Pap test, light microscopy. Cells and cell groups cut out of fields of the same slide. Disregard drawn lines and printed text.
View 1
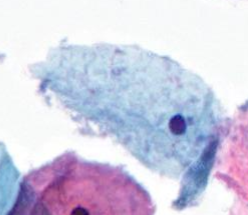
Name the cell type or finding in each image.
Gardnerella vaginalis (shift in flora suggestive of bacterial vaginosis). Category: organism.
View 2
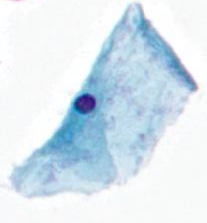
The finding here is superficial squamous cell(s).
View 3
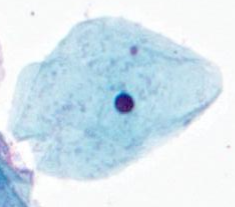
Superficial squamous cell(s).
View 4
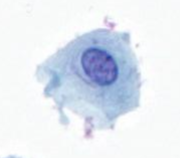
Seen here: squamous metaplasia (category: non-neoplastic finding).
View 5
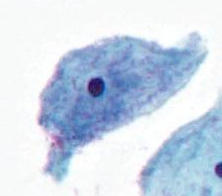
Read as Gardnerella vaginalis (shift in flora suggestive of bacterial vaginosis).
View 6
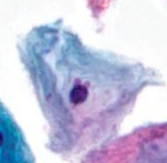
Superficial squamous cell(s). Category: normal cellular component.